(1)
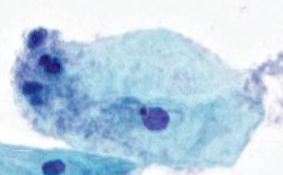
Papanicolaou-stained cervical cytology.
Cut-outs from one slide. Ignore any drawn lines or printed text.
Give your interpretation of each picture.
The finding here is intermediate squamous cell(s).
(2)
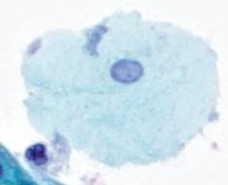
This shows intermediate squamous cell(s).
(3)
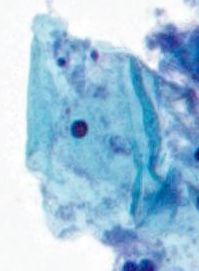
Read as shift in flora suggestive of bacterial vaginosis.
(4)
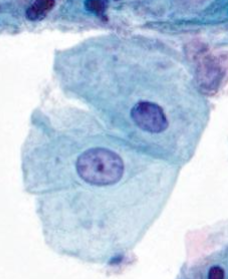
Intermediate squamous cell(s). Category: normal cellular component.
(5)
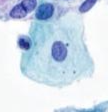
Read as intermediate squamous cell(s).
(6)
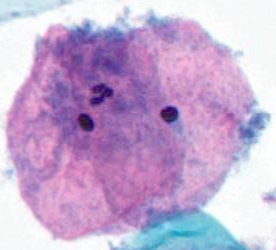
Seen here: shift in flora suggestive of bacterial vaginosis (category: organism).